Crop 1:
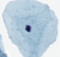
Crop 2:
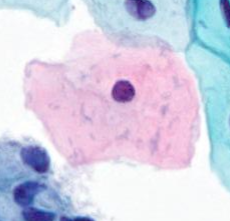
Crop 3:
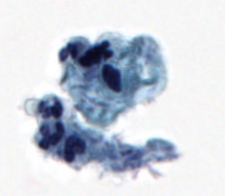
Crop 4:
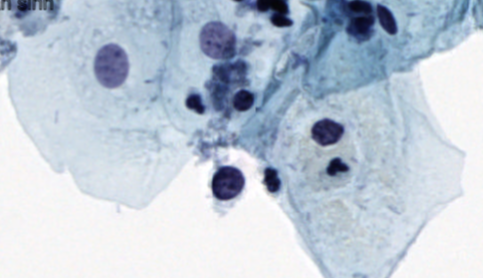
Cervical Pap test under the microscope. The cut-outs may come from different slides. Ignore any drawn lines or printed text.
{"crop_1": "superficial squamous cell(s)", "crop_2": "superficial squamous cell(s)", "crop_3": "neutrophil(s)", "crop_4": "intermediate squamous cell(s)"}